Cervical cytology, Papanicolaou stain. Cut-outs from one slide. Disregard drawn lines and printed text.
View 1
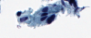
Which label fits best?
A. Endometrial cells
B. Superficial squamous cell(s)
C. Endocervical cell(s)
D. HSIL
C. Endocervical cell(s)
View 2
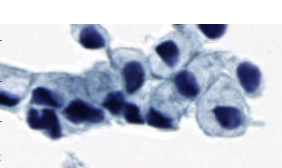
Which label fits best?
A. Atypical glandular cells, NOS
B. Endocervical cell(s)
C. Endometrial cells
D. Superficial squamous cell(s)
B. Endocervical cell(s)
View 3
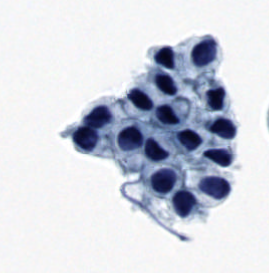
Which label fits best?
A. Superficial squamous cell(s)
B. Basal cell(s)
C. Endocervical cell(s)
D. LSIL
C. Endocervical cell(s)